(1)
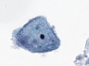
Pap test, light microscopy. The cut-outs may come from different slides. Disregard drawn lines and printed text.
The finding here is Gardnerella vaginalis.
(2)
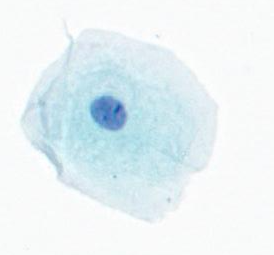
Intermediate squamous cell(s).
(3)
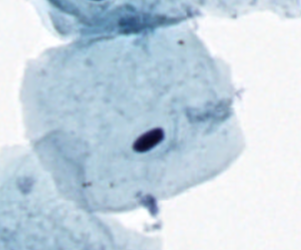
The finding here is superficial squamous cell(s).
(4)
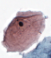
Seen here: superficial squamous cell(s) (category: normal cellular component).
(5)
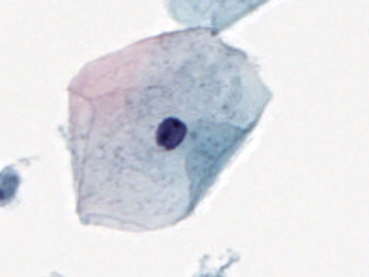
Read as intermediate squamous cell(s).
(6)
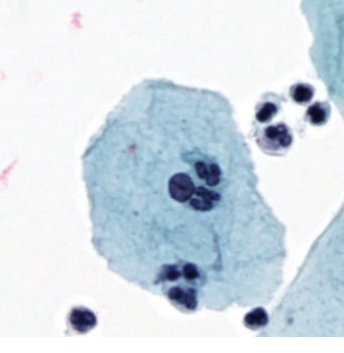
Seen here: intermediate squamous cell(s) (category: normal cellular component).